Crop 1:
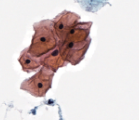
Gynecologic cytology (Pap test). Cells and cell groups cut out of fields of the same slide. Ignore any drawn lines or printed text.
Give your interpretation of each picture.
Superficial squamous cell(s).
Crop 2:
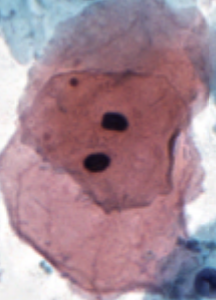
Read as superficial squamous cell(s).
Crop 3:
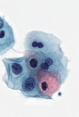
Seen here: LSIL (category: epithelial cell abnormality, squamous).
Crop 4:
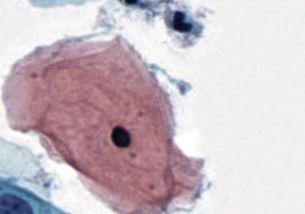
Superficial squamous cell(s).
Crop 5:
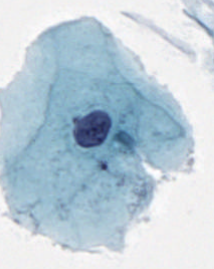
Read as intermediate squamous cell(s).
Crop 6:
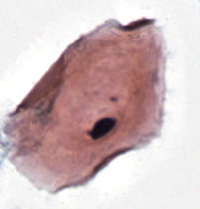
This shows superficial squamous cell(s).